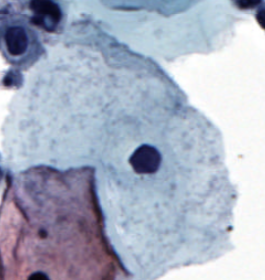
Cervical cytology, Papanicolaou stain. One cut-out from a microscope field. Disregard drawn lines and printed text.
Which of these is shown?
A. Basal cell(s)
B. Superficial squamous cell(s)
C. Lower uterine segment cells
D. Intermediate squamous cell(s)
B. Superficial squamous cell(s)